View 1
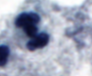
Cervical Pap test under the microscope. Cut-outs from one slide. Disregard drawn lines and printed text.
{"finding": "neutrophil(s)"}
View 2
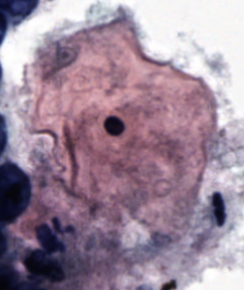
{"finding": "superficial squamous cell(s)", "category": "normal cellular component"}
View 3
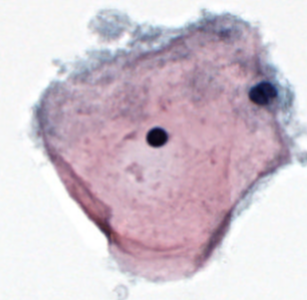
{"finding": "superficial squamous cell(s)", "category": "normal cellular component"}